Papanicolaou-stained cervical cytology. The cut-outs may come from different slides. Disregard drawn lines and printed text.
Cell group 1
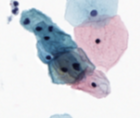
The finding here is atypical squamous cells of undetermined significance (ASC-US).
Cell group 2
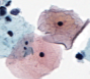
Read as superficial squamous cell(s).